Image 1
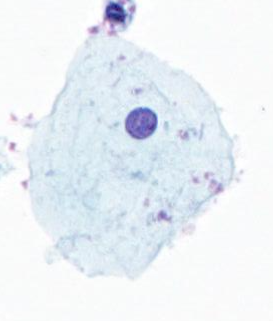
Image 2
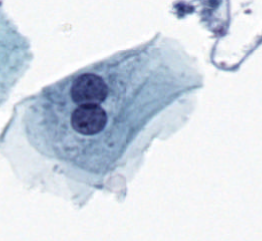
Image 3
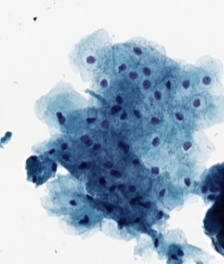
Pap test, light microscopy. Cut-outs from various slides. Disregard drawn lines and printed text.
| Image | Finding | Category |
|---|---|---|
| 1 | intermediate squamous cell(s) | normal cellular component |
| 2 | intermediate squamous cell(s) | normal cellular component |
| 3 | intermediate squamous cell(s) | normal cellular component |